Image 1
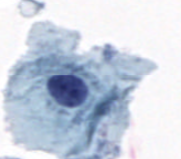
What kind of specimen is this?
Cervical cytology, Papanicolaou stain.
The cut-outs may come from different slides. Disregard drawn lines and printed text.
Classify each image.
Interpretation: intermediate squamous cell(s).
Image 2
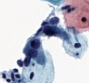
ASC-H. Category: epithelial cell abnormality, squamous.
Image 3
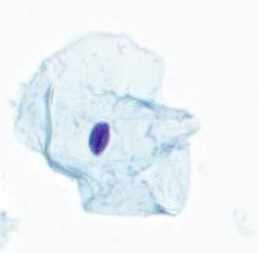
Atypical squamous cells of undetermined significance (ASC-US).
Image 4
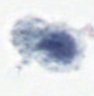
This shows Trichomonas vaginalis.
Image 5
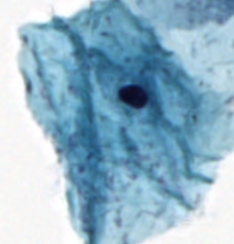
This shows superficial squamous cell(s).
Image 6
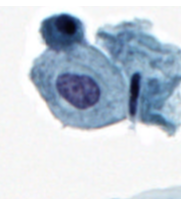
Atypical squamous cells of undetermined significance (ASC-US).